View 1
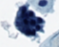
Papanicolaou-stained cervical cytology.
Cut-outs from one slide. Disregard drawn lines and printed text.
{"finding": "parabasal cell(s)", "category": "normal cellular component"}
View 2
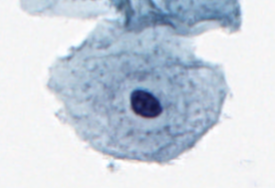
{"finding": "superficial squamous cell(s)", "category": "normal cellular component"}
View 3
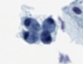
{"finding": "endocervical cell(s)", "category": "normal cellular component"}
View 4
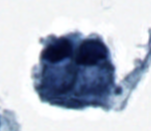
{"finding": "endocervical cell(s)", "category": "normal cellular component"}
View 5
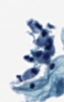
{"finding": "endocervical cell(s)", "category": "normal cellular component"}
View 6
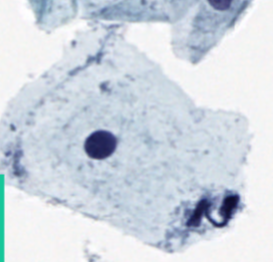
{"finding": "superficial squamous cell(s)", "category": "normal cellular component"}
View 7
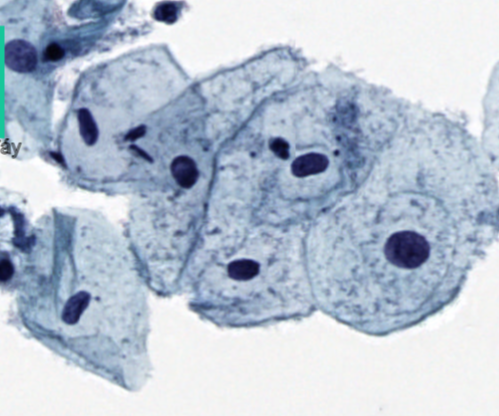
{"finding": "superficial squamous cell(s)", "category": "normal cellular component"}
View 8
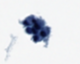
{"finding": "endocervical cell(s)", "category": "normal cellular component"}